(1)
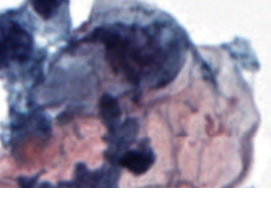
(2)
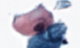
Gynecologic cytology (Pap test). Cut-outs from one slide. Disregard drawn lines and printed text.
Image 1: superficial squamous cell(s)
Image 2: keratotic change